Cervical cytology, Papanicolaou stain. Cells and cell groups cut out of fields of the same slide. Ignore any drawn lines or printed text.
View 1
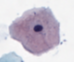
Superficial squamous cell(s). Category: normal cellular component.
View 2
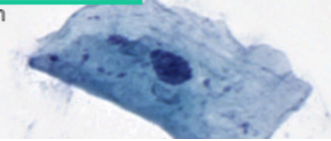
Seen here: intermediate squamous cell(s) (category: normal cellular component).
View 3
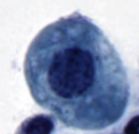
This shows atypical squamous cells of undetermined significance (ASC-US).